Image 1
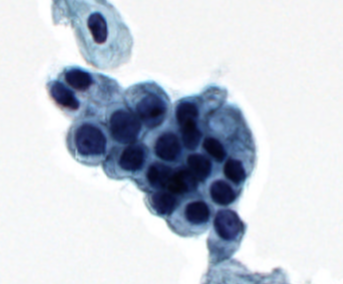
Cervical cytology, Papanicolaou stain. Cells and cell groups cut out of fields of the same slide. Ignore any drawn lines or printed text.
Endocervical glandular cell(s).
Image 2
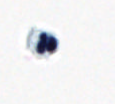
The finding here is polymorphonuclear neutrophil(s).
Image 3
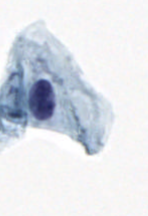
Seen here: intermediate squamous cell(s) (category: normal cellular component).
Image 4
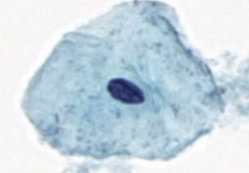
Read as intermediate squamous cell(s).
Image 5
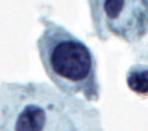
Interpretation: squamous metaplasia.
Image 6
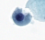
Squamous metaplasia.